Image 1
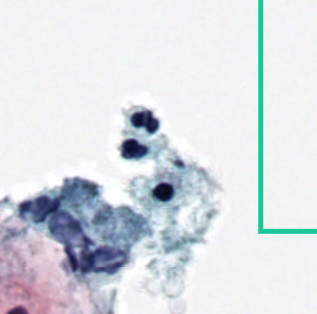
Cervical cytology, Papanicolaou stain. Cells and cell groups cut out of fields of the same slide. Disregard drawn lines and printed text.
Interpretation: neutrophil(s).
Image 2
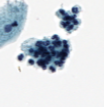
This shows neutrophil(s).
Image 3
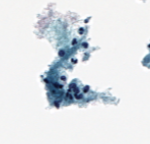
Interpretation: neutrophil(s).
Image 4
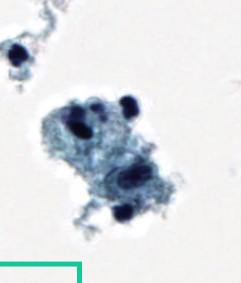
The finding here is neutrophil(s).
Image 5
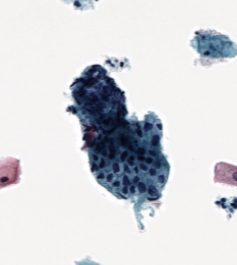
Read as endocervical glandular cell(s).
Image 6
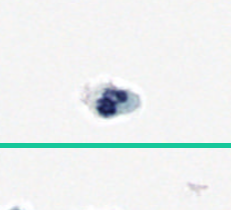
The finding here is neutrophil(s).